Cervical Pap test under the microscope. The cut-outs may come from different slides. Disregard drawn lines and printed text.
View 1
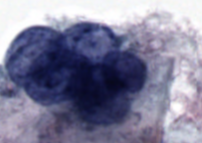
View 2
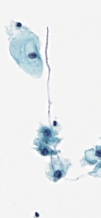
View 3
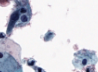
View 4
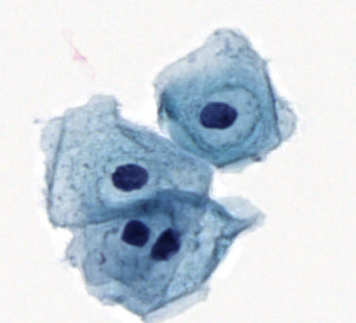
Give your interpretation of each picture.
View 1: endometrial cells
View 2: Candida spp.
View 3: Trichomonas vaginalis
View 4: intermediate squamous cell(s)